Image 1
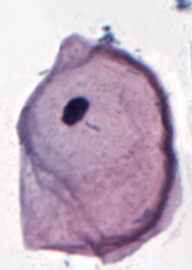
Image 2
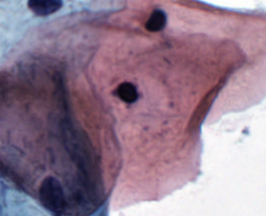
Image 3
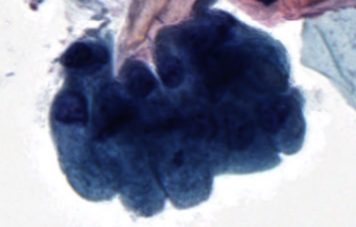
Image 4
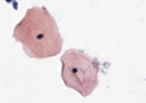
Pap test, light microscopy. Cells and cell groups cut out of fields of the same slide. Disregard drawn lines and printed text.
Image 1: superficial squamous cell(s)
Image 2: superficial squamous cell(s)
Image 3: endocervical glandular cell(s)
Image 4: superficial squamous cell(s)